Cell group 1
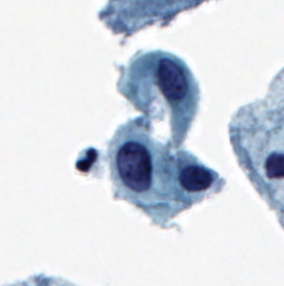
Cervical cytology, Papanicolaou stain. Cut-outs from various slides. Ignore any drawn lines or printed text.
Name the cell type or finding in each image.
Seen here: squamous metaplasia (category: non-neoplastic finding).
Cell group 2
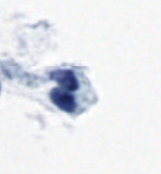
This shows neutrophil(s).
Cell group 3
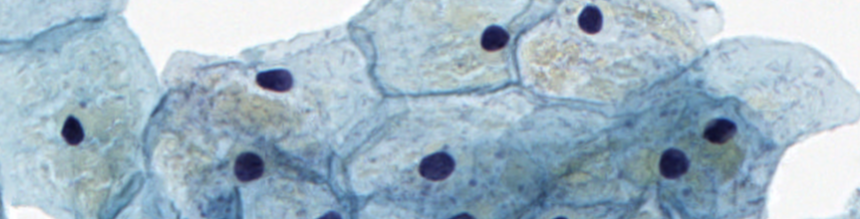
Intermediate squamous cell(s). Category: normal cellular component.
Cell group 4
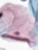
Superficial squamous cell(s). Category: normal cellular component.
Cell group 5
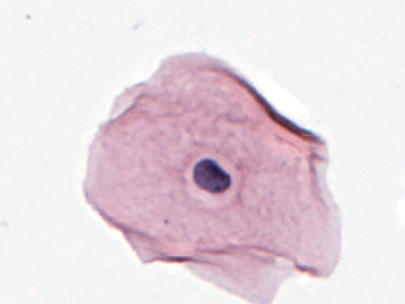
This shows superficial squamous cell(s).